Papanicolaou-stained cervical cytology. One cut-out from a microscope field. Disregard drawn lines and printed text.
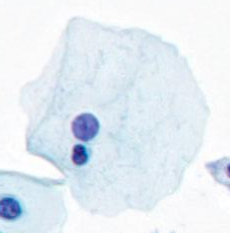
Intermediate squamous cell(s).